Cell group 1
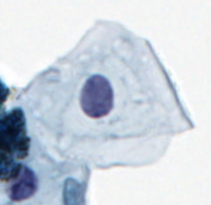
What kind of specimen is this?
Gynecologic cytology (Pap test).
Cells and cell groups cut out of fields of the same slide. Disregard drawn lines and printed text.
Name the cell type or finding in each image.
Intermediate squamous cell(s).
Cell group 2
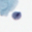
This shows Trichomonas vaginalis.
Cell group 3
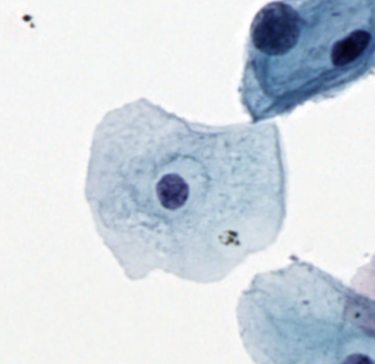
Interpretation: intermediate squamous cell(s).
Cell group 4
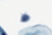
Read as Trichomonas vaginalis.
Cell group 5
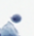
This shows Trichomonas vaginalis.